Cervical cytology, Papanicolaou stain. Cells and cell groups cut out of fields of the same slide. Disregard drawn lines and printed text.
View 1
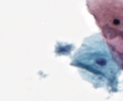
Trichomonas vaginalis. Category: organism.
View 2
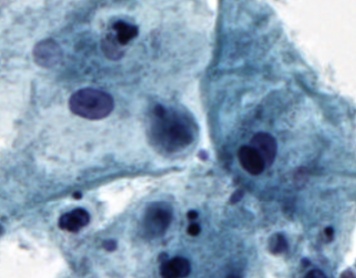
Trichomonas vaginalis.
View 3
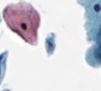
The finding here is Trichomonas vaginalis.
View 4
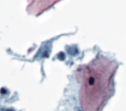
This shows Trichomonas vaginalis.
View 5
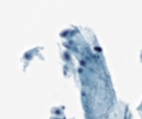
Trichomonas vaginalis.
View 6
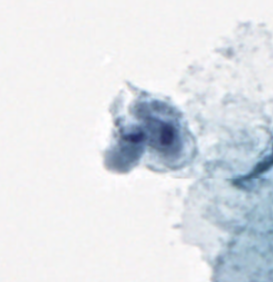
Trichomonas vaginalis.